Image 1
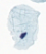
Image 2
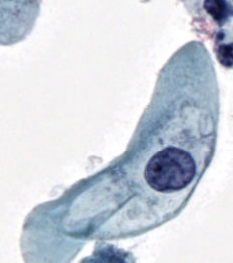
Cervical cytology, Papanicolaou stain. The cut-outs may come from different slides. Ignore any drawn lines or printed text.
{"image_1": "intermediate squamous cell(s)", "image_2": "LSIL"}